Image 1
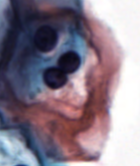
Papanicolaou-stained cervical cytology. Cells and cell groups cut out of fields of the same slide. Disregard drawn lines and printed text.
{"finding": "LSIL", "category": "epithelial cell abnormality, squamous"}
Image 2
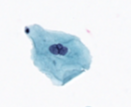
{"finding": "ASC-US", "category": "epithelial cell abnormality, squamous"}
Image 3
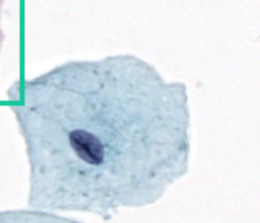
{"finding": "intermediate squamous cell(s)", "category": "normal cellular component"}
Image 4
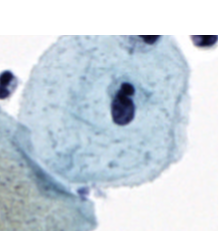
{"finding": "intermediate squamous cell(s)", "category": "normal cellular component"}
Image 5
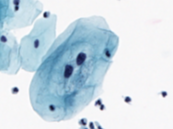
{"finding": "ASC-US", "category": "epithelial cell abnormality, squamous"}